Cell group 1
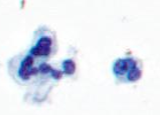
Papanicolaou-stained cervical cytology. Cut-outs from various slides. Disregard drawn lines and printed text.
This shows polymorphonuclear neutrophil(s).
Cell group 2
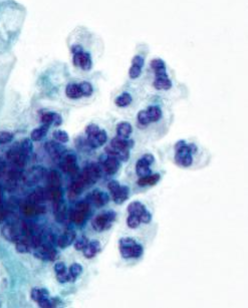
Polymorphonuclear neutrophil(s).
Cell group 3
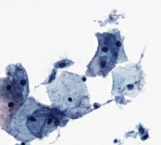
The finding here is shift in flora suggestive of bacterial vaginosis.
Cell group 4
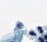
The finding here is Trichomonas vaginalis.
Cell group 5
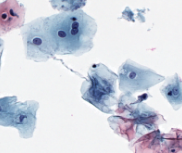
Interpretation: fungal organisms morphologically consistent with Candida spp.